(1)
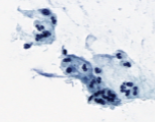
Pap test, light microscopy.
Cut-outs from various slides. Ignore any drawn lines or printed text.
{"finding": "neutrophil(s)"}
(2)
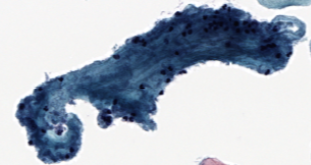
{"finding": "neutrophil(s)"}
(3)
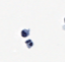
{"finding": "neutrophil(s)"}
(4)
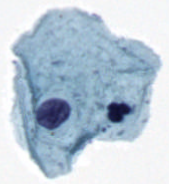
{"finding": "intermediate squamous cell(s)", "category": "normal cellular component"}
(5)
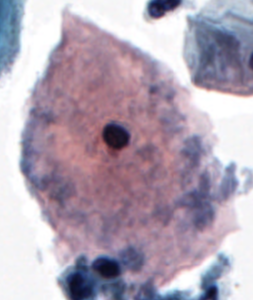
{"finding": "Gardnerella vaginalis", "category": "organism"}